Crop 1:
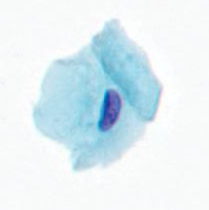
Gynecologic cytology (Pap test).
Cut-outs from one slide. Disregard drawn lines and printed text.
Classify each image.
Intermediate squamous cell(s). Category: normal cellular component.
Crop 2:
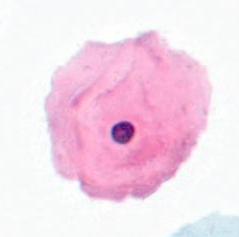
Seen here: superficial squamous cell(s) (category: normal cellular component).
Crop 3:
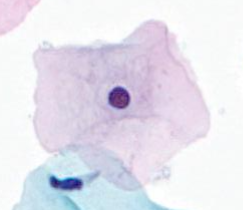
Read as superficial squamous cell(s).
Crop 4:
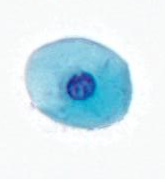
Interpretation: squamous metaplasia.
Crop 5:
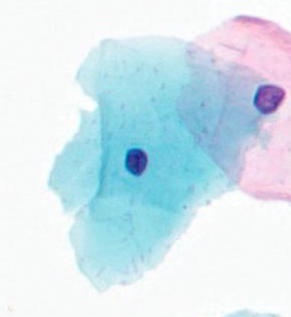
Read as superficial squamous cell(s).
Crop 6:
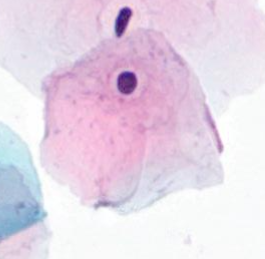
Superficial squamous cell(s). Category: normal cellular component.